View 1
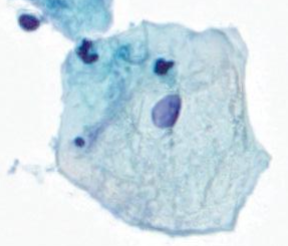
Pap test, light microscopy.
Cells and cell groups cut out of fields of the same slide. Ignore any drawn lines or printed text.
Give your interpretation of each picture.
Intermediate squamous cell(s). Category: normal cellular component.
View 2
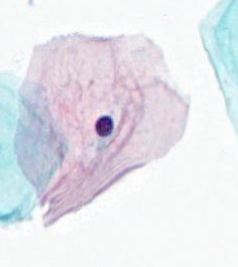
Superficial squamous cell(s). Category: normal cellular component.
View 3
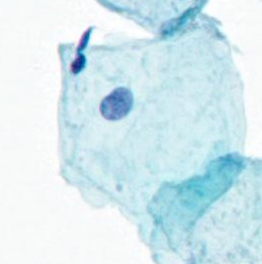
Interpretation: intermediate squamous cell(s).
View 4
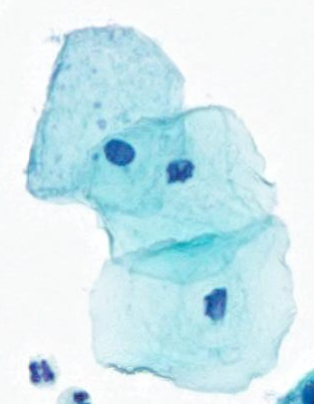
The finding here is intermediate squamous cell(s).
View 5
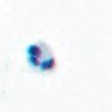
The finding here is polymorphonuclear neutrophil(s).
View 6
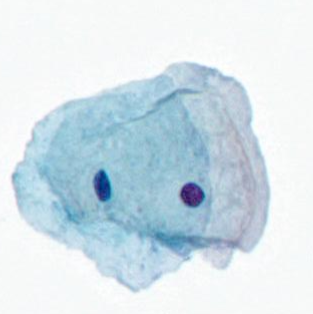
Superficial squamous cell(s).